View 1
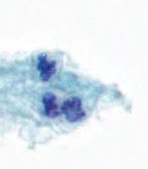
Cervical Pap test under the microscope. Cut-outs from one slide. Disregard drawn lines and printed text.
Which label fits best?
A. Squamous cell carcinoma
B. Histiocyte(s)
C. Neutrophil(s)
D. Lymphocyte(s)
C. Neutrophil(s)
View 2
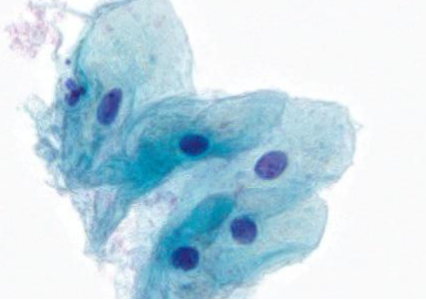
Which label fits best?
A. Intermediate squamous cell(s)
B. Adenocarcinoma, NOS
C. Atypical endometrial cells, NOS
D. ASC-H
A. Intermediate squamous cell(s)
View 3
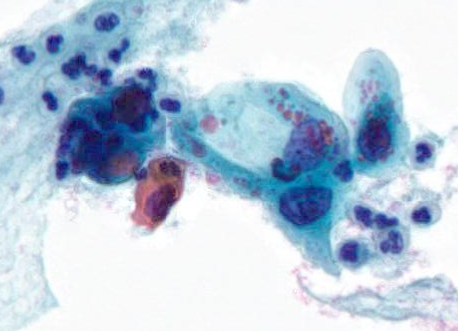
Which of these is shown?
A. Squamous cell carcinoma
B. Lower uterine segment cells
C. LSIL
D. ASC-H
A. Squamous cell carcinoma